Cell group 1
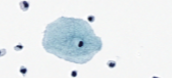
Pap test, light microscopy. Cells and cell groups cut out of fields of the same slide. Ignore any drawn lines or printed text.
{"finding": "superficial squamous cell(s)", "category": "normal cellular component"}
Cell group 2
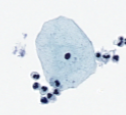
{"finding": "superficial squamous cell(s)", "category": "normal cellular component"}
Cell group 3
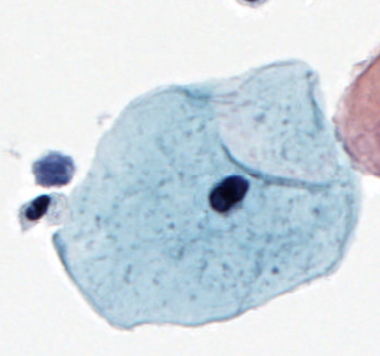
{"finding": "intermediate squamous cell(s)", "category": "normal cellular component"}
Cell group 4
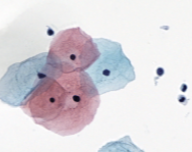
{"finding": "superficial squamous cell(s)", "category": "normal cellular component"}